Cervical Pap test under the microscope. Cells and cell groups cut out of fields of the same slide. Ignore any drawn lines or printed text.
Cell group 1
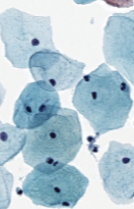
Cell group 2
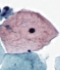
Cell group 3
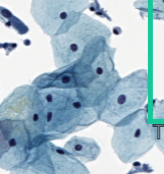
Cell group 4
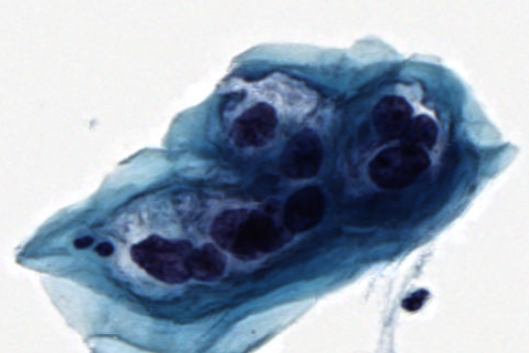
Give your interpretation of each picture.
Cell group 1: intermediate squamous cell(s)
Cell group 2: superficial squamous cell(s)
Cell group 3: intermediate squamous cell(s)
Cell group 4: LSIL